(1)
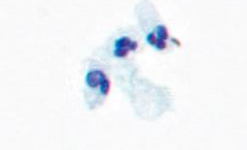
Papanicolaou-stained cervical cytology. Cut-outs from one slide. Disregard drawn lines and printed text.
Read as neutrophil(s).
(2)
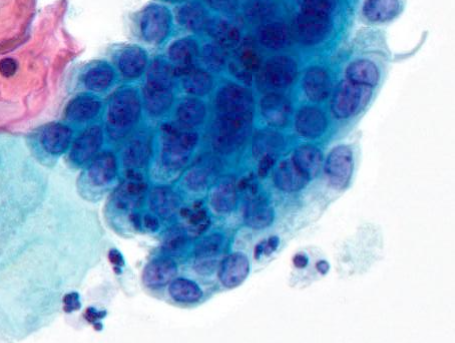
The finding here is endocervical glandular cell(s).
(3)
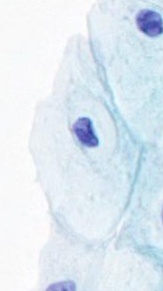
This shows intermediate squamous cell(s).
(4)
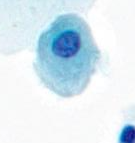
Squamous metaplasia. Category: non-neoplastic finding.
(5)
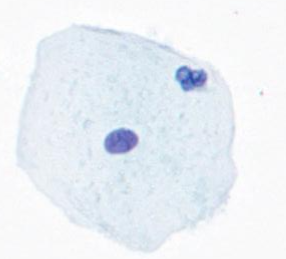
Interpretation: intermediate squamous cell(s).
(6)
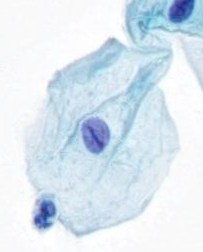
The finding here is intermediate squamous cell(s).
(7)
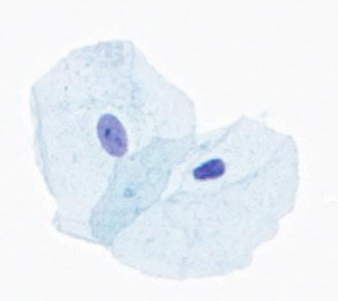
Read as intermediate squamous cell(s).
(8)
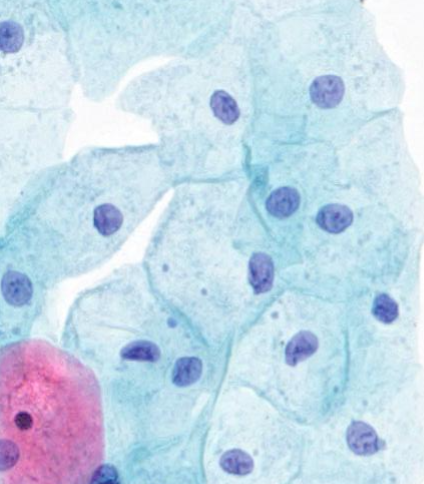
Read as intermediate squamous cell(s).